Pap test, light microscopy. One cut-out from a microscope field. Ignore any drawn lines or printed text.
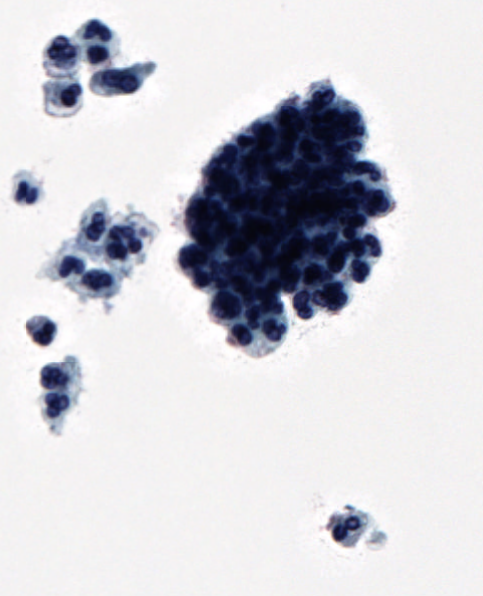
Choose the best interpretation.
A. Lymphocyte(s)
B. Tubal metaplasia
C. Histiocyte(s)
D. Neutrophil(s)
D. Neutrophil(s)